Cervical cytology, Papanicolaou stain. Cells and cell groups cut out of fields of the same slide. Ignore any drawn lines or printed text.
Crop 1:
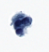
Finding: atypical squamous cells, cannot exclude HSIL (ASC-H)
Category: epithelial cell abnormality, squamous
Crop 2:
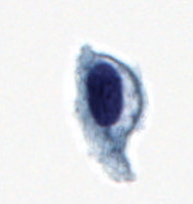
Finding: low-grade squamous intraepithelial lesion (LSIL)
Category: epithelial cell abnormality, squamous